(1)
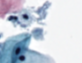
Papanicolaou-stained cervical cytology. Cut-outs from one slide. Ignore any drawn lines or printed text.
{"finding": "Trichomonas vaginalis", "category": "organism"}
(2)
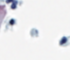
{"finding": "Trichomonas vaginalis", "category": "organism"}
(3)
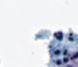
{"finding": "Trichomonas vaginalis", "category": "organism"}